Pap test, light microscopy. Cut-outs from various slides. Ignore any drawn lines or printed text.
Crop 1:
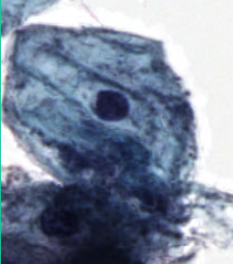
Gardnerella vaginalis. Category: organism.
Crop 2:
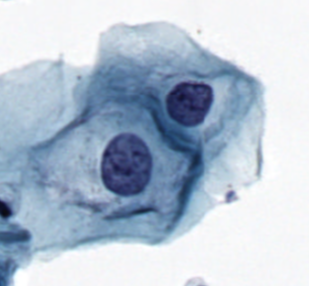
This shows LSIL.
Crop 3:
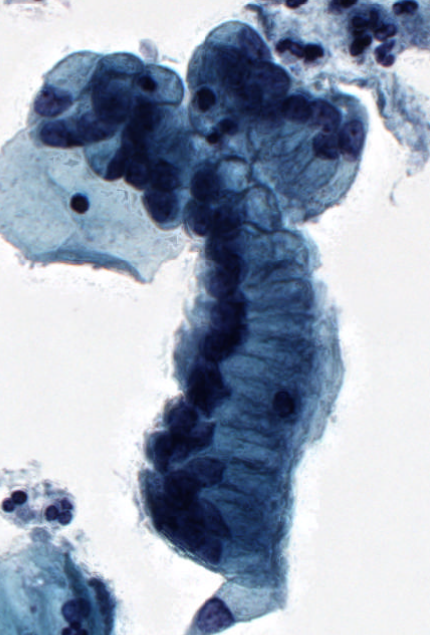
This shows endocervical glandular cell(s).